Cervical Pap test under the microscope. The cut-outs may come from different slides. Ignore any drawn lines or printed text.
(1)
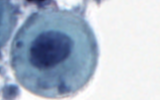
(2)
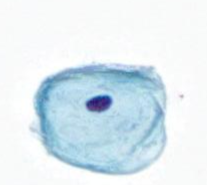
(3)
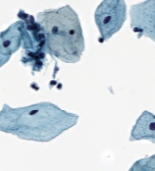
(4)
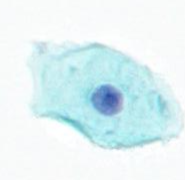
Image 1: parabasal cell(s)
Image 2: superficial squamous cell(s)
Image 3: intermediate squamous cell(s)
Image 4: intermediate squamous cell(s)